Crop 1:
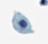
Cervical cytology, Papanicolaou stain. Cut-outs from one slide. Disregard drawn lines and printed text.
{"finding": "squamous metaplasia", "category": "non-neoplastic finding"}
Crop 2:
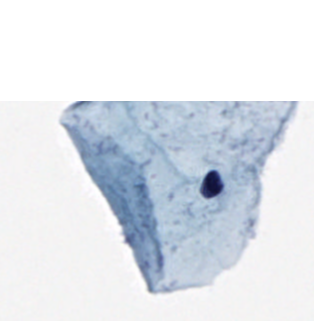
{"finding": "superficial squamous cell(s)", "category": "normal cellular component"}
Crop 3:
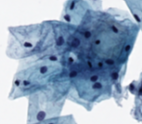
{"finding": "Gardnerella vaginalis", "category": "organism"}
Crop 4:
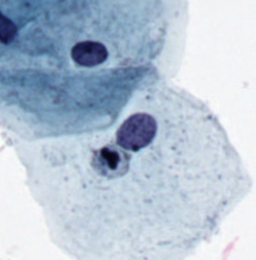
{"finding": "intermediate squamous cell(s)", "category": "normal cellular component"}
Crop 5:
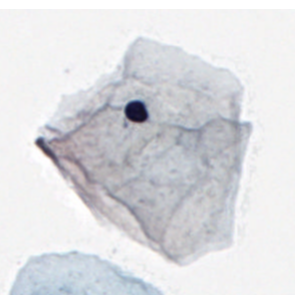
{"finding": "superficial squamous cell(s)", "category": "normal cellular component"}